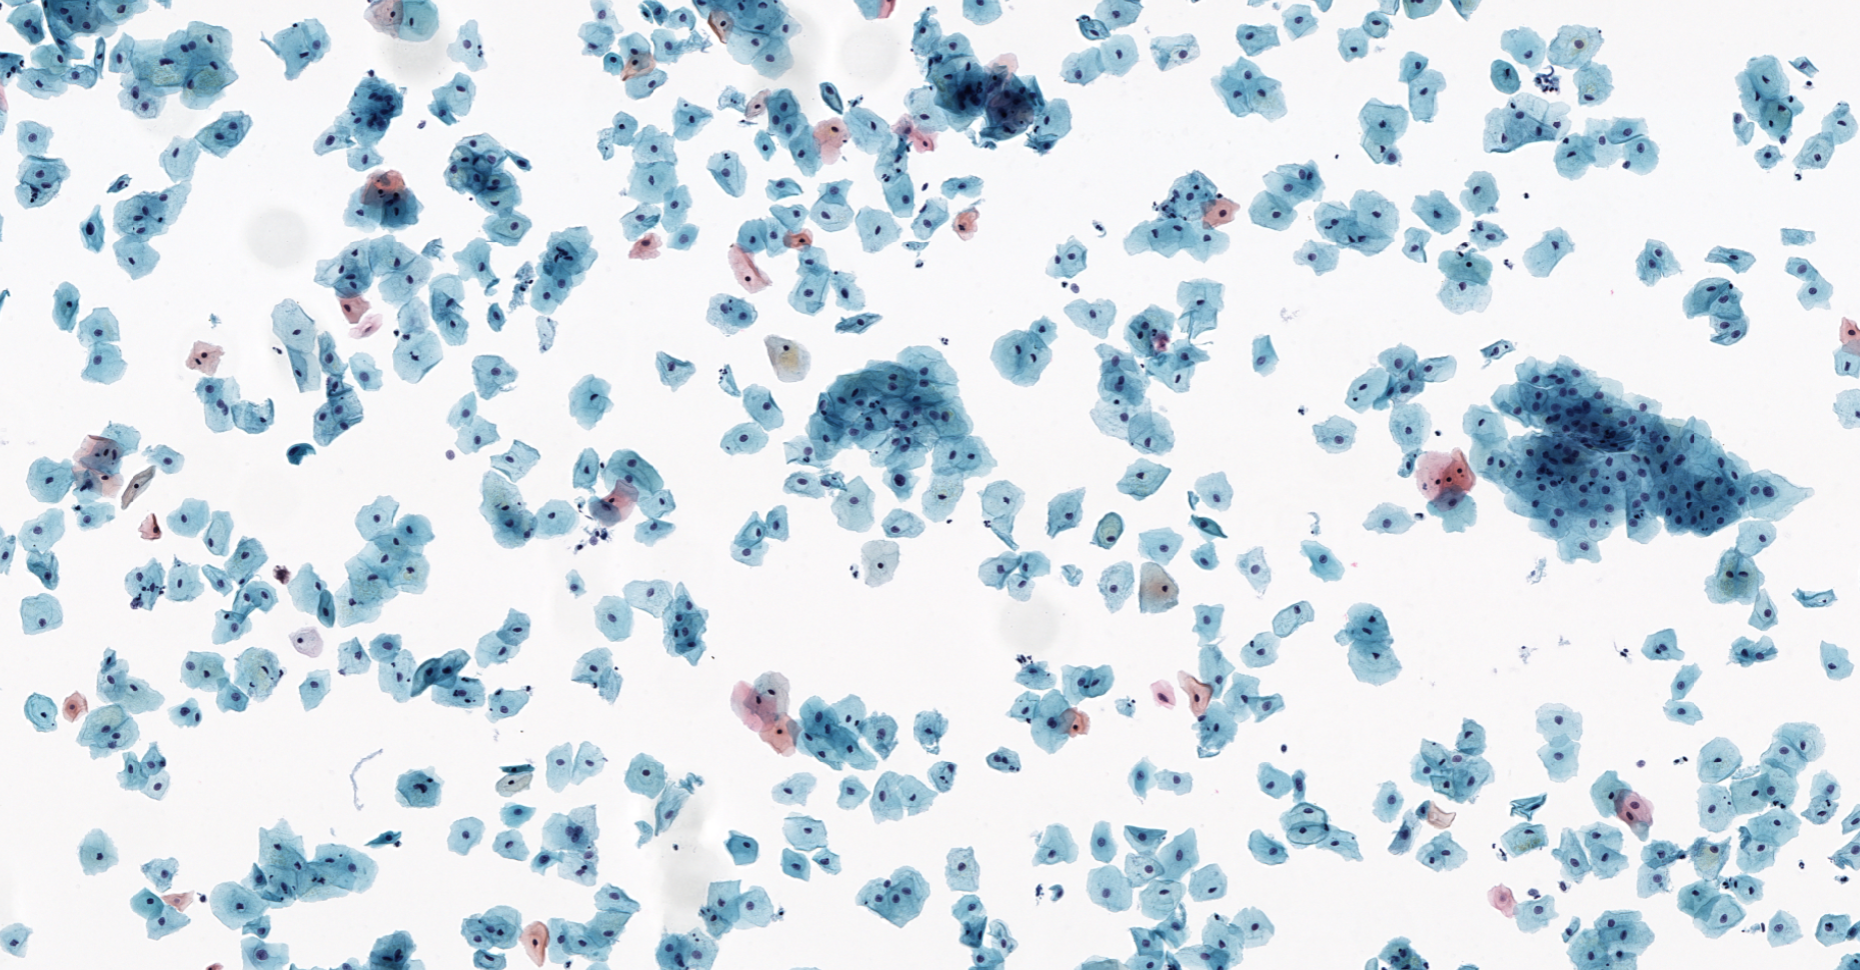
Pap test, light microscopy.
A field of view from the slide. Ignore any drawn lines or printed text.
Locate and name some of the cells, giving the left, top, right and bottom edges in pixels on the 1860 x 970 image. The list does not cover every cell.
Low-grade squamous intraepithelial lesion (LSIL) at left=846, top=449, right=940, bottom=539